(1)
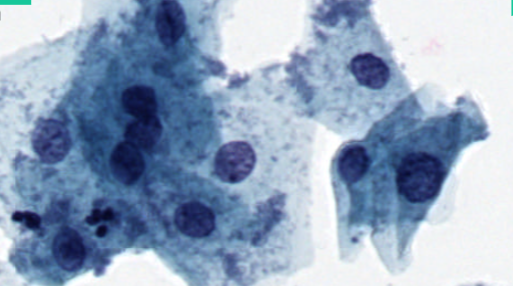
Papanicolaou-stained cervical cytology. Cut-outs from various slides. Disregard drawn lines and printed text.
Finding: intermediate squamous cell(s)
Category: normal cellular component
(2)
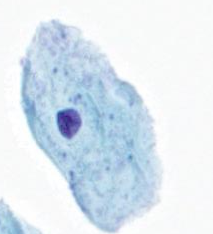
Finding: intermediate squamous cell(s)
Category: normal cellular component
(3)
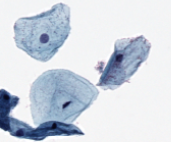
Finding: intermediate squamous cell(s)
Category: normal cellular component
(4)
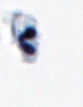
Finding: polymorphonuclear neutrophil(s)